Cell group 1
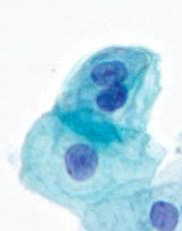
Cervical Pap test under the microscope.
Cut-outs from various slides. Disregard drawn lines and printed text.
Intermediate squamous cell(s).
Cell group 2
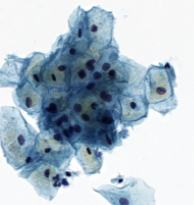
Seen here: intermediate squamous cell(s) (category: normal cellular component).
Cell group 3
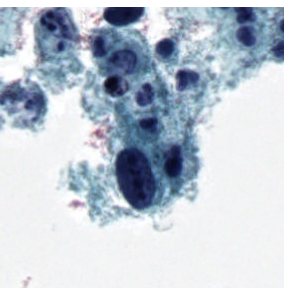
This shows high-grade squamous intraepithelial lesion (HSIL).
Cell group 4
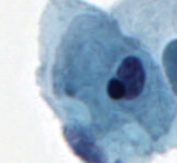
The finding here is intermediate squamous cell(s).